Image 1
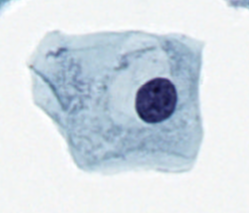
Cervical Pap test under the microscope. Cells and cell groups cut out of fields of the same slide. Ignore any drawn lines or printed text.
Finding: intermediate squamous cell(s)
Category: normal cellular component
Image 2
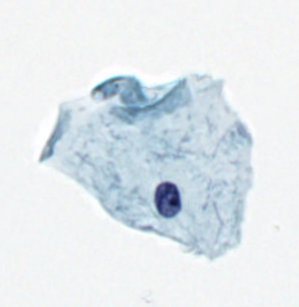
Finding: intermediate squamous cell(s)
Category: normal cellular component
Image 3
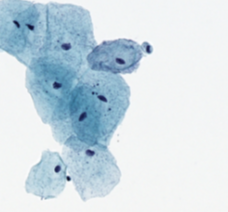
Finding: superficial squamous cell(s)
Category: normal cellular component